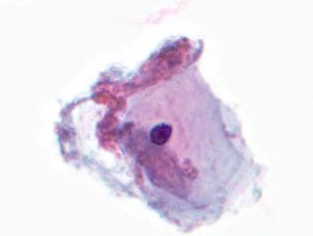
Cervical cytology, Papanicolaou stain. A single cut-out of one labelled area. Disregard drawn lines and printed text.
Finding: superficial squamous cell(s)
Category: normal cellular component